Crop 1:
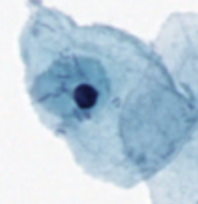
Gynecologic cytology (Pap test).
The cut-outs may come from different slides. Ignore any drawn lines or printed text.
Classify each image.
Read as superficial squamous cell(s).
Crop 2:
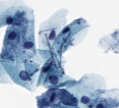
Seen here: Candida spp. (category: organism).
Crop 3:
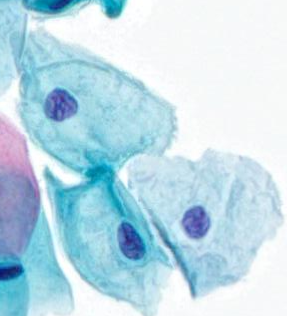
Intermediate squamous cell(s).
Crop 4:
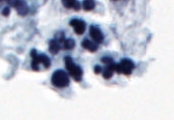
Interpretation: polymorphonuclear neutrophil(s).
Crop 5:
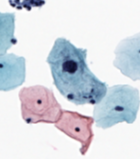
Read as low-grade squamous intraepithelial lesion (LSIL).
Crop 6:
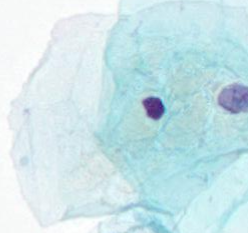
Seen here: superficial squamous cell(s) (category: normal cellular component).
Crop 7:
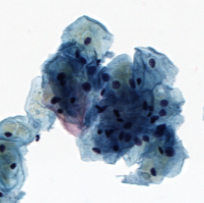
Read as intermediate squamous cell(s).
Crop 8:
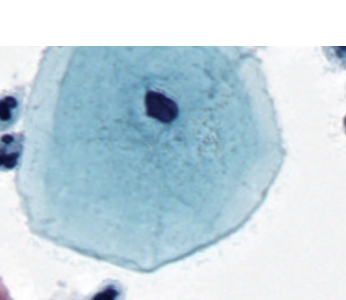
Interpretation: intermediate squamous cell(s).